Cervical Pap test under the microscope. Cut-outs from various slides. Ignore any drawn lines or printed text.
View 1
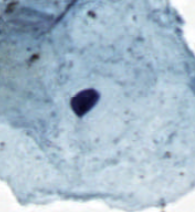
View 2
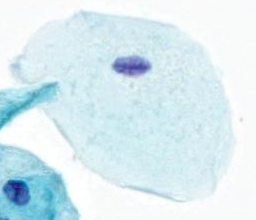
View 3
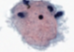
View 1: intermediate squamous cell(s)
View 2: intermediate squamous cell(s)
View 3: superficial squamous cell(s)